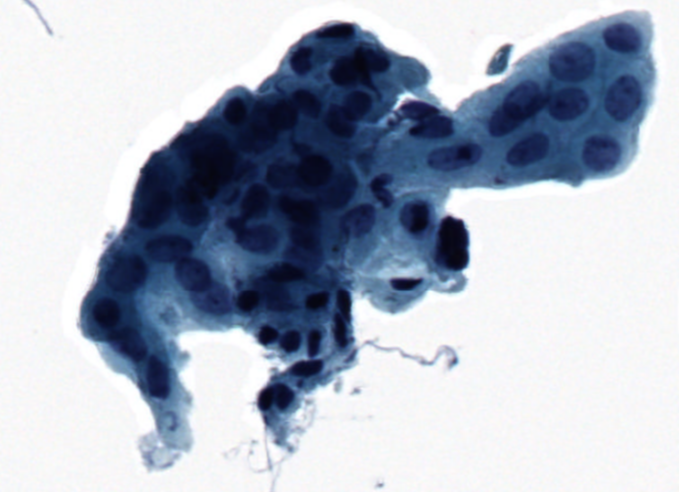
Gynecologic cytology (Pap test).
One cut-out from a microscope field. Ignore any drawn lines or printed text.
Finding: endocervical glandular cell(s)
Category: normal cellular component